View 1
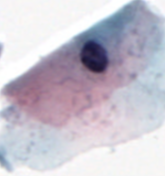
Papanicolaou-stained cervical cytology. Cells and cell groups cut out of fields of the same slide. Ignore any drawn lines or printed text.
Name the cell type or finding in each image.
Superficial squamous cell(s). Category: normal cellular component.
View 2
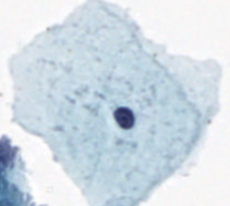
The finding here is superficial squamous cell(s).
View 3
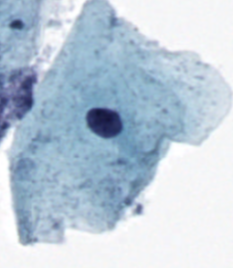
Intermediate squamous cell(s). Category: normal cellular component.
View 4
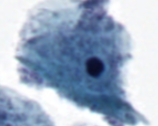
This shows superficial squamous cell(s).
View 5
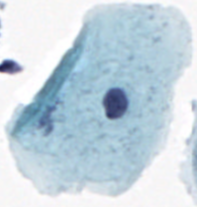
This shows intermediate squamous cell(s).